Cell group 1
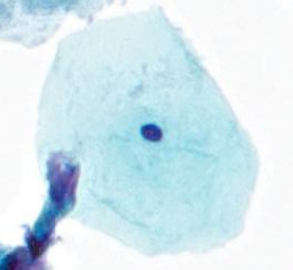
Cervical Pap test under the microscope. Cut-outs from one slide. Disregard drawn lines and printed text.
Finding: superficial squamous cell(s)
Category: normal cellular component
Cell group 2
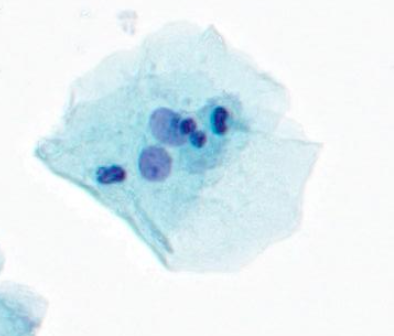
Finding: intermediate squamous cell(s)
Category: normal cellular component
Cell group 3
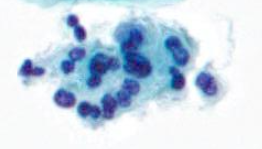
Finding: polymorphonuclear neutrophil(s)